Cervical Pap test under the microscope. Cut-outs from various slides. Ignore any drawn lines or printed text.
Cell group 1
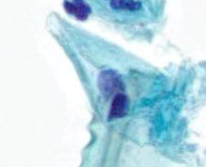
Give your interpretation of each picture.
Interpretation: intermediate squamous cell(s).
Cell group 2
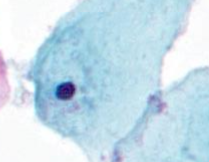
Read as superficial squamous cell(s).
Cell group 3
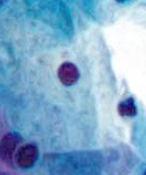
This shows superficial squamous cell(s).
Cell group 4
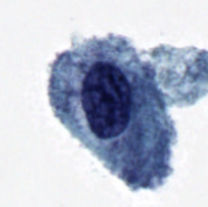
This shows LSIL.
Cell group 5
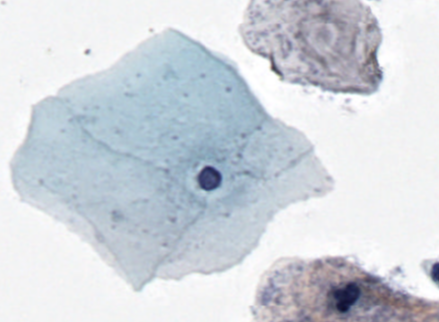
Superficial squamous cell(s).
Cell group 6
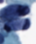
Endocervical cell(s).
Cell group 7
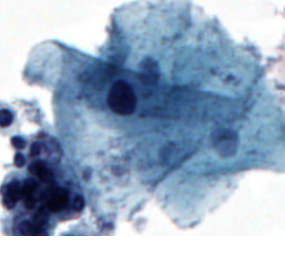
The finding here is intermediate squamous cell(s).
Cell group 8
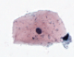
Interpretation: superficial squamous cell(s).